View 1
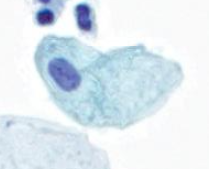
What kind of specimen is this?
Cervical Pap test under the microscope.
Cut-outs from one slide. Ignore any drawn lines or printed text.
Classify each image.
Read as ASC-US.
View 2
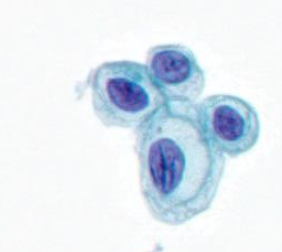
ASC-H.
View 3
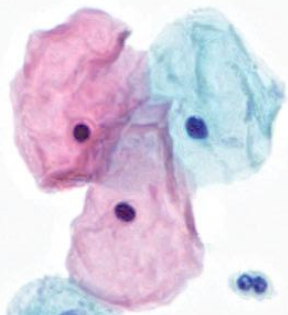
This shows superficial squamous cell(s).
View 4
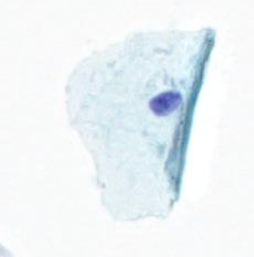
Intermediate squamous cell(s). Category: normal cellular component.
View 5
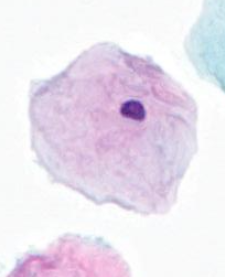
Read as superficial squamous cell(s).
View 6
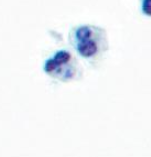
The finding here is polymorphonuclear neutrophil(s).